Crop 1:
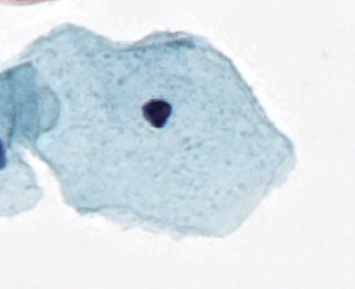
Pap test, light microscopy.
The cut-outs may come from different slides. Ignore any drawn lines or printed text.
{"finding": "superficial squamous cell(s)", "category": "normal cellular component"}
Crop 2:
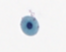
{"finding": "parabasal cell(s)", "category": "normal cellular component"}